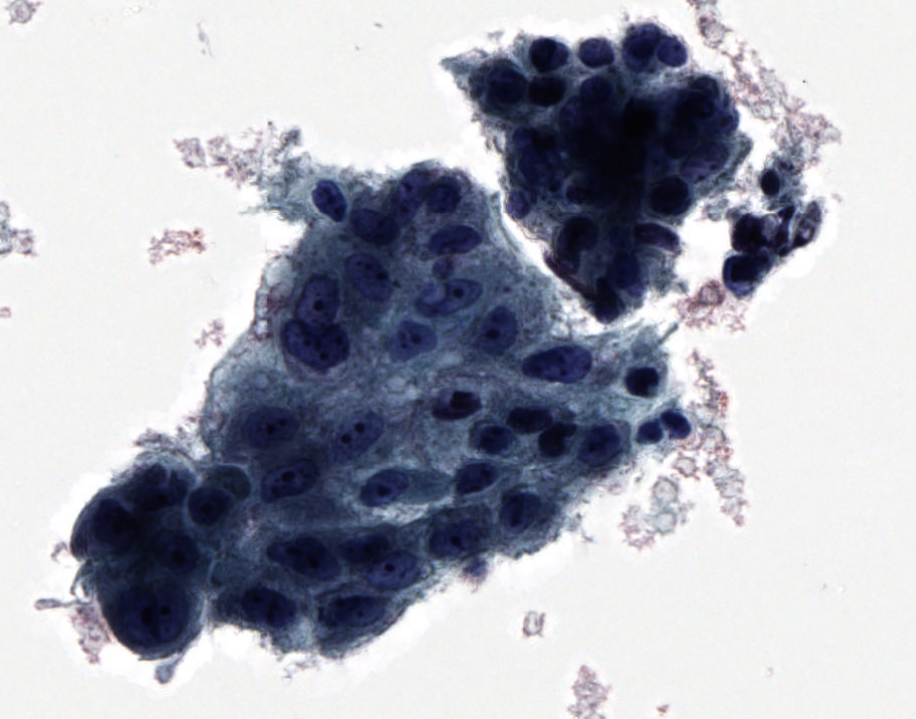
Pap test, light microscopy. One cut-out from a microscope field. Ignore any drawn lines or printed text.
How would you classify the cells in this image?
The finding here is high-grade squamous intraepithelial lesion (HSIL).